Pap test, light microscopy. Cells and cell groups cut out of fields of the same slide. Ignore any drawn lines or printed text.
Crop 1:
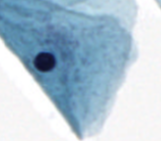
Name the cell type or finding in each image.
Read as superficial squamous cell(s).
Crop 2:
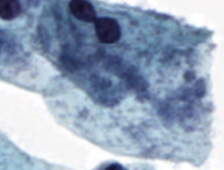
Seen here: Gardnerella vaginalis (category: organism).
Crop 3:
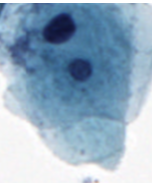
Read as superficial squamous cell(s).
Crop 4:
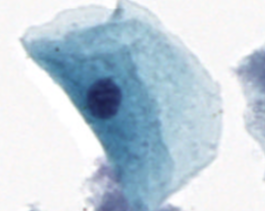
Read as intermediate squamous cell(s).
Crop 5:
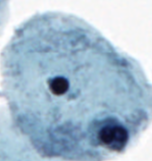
Read as superficial squamous cell(s).